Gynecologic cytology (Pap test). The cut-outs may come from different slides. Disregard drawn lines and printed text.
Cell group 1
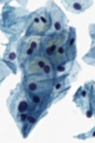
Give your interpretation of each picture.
The finding here is atypical squamous cells of undetermined significance (ASC-US).
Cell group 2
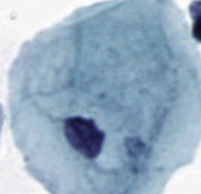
Interpretation: superficial squamous cell(s).